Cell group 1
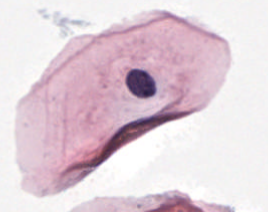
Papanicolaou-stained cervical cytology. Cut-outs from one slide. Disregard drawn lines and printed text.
This shows superficial squamous cell(s).
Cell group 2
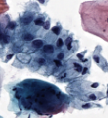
The finding here is endocervical cell(s).
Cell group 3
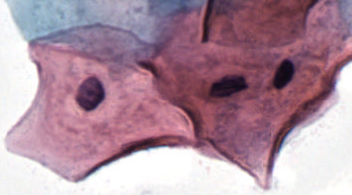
Interpretation: superficial squamous cell(s).
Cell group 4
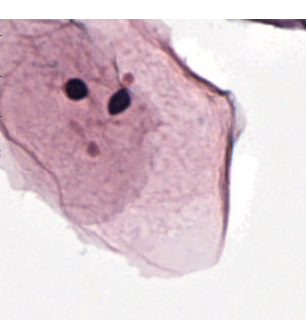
This shows superficial squamous cell(s).
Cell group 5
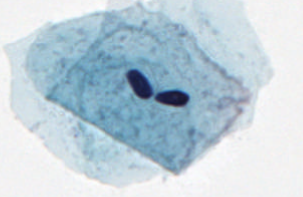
Intermediate squamous cell(s).